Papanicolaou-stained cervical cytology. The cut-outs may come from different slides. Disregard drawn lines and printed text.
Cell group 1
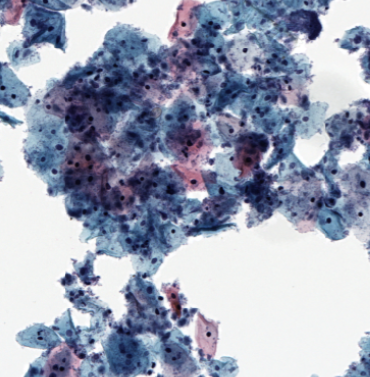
Finding: Gardnerella vaginalis (shift in flora suggestive of bacterial vaginosis)
Category: organism
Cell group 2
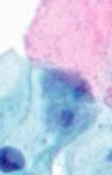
Finding: Trichomonas vaginalis
Category: organism
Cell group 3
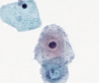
Finding: Gardnerella vaginalis (shift in flora suggestive of bacterial vaginosis)
Category: organism
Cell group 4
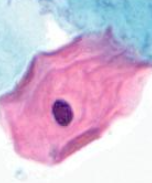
Finding: superficial squamous cell(s)
Category: normal cellular component
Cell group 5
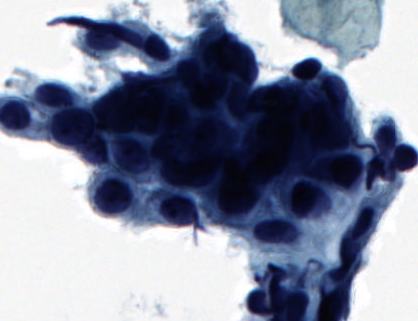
Finding: HSIL
Category: epithelial cell abnormality, squamous
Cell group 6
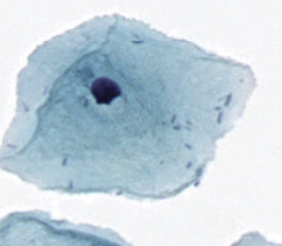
Finding: superficial squamous cell(s)
Category: normal cellular component
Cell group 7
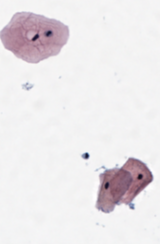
Finding: superficial squamous cell(s)
Category: normal cellular component
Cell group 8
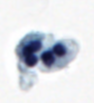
Finding: neutrophil(s)